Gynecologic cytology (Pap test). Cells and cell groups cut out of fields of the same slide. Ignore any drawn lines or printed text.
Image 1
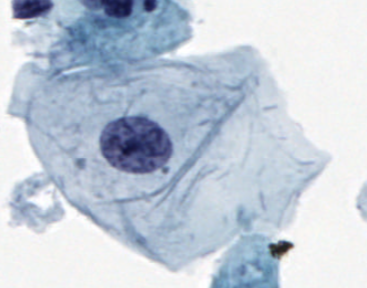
Finding: intermediate squamous cell(s)
Category: normal cellular component
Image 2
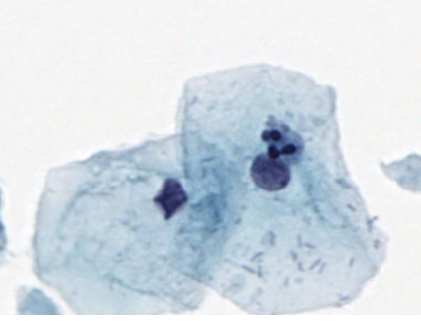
Finding: intermediate squamous cell(s)
Category: normal cellular component